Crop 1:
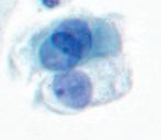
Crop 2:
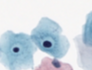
Papanicolaou-stained cervical cytology.
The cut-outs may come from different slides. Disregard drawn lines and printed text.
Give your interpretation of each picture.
Crop 1: endocervical glandular cell(s)
Crop 2: ASC-US